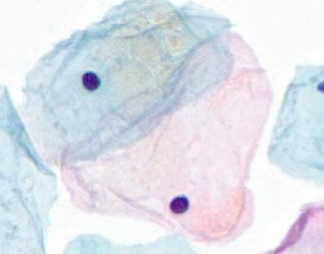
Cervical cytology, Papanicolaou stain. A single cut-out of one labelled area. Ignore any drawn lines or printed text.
Finding: superficial squamous cell(s)
Category: normal cellular component